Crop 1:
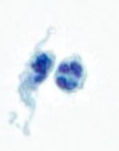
Cervical cytology, Papanicolaou stain.
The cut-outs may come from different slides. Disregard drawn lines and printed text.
Polymorphonuclear neutrophil(s).
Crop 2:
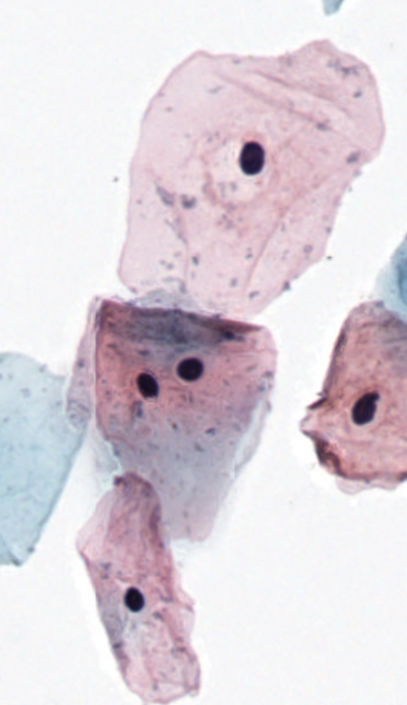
Superficial squamous cell(s). Category: normal cellular component.
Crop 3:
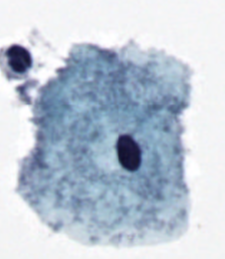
Superficial squamous cell(s).
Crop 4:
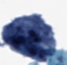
Gardnerella vaginalis (shift in flora suggestive of bacterial vaginosis). Category: organism.
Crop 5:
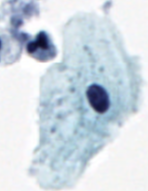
Seen here: superficial squamous cell(s) (category: normal cellular component).